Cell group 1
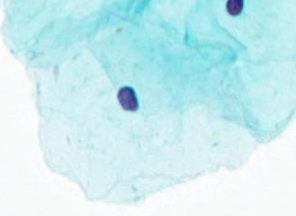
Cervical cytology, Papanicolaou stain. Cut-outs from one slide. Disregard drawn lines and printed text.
Intermediate squamous cell(s). Category: normal cellular component.
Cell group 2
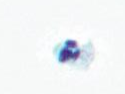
This shows neutrophil(s).
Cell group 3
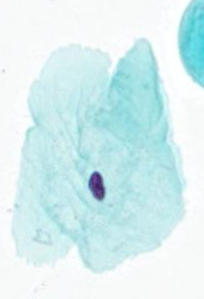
This shows superficial squamous cell(s).
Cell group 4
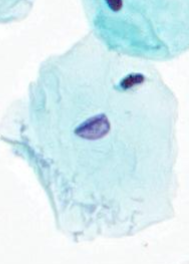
This shows intermediate squamous cell(s).